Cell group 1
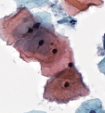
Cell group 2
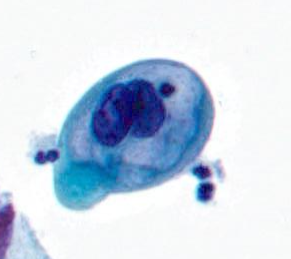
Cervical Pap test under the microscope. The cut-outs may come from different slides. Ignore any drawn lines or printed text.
Cell group 1: superficial squamous cell(s)
Cell group 2: low-grade squamous intraepithelial lesion (LSIL)